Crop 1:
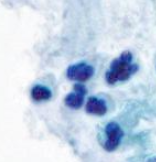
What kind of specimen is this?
Cervical Pap test under the microscope.
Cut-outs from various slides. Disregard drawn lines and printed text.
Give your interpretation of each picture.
The finding here is neutrophil(s).
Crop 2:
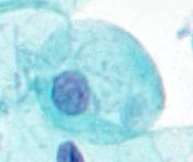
Squamous metaplasia. Category: non-neoplastic finding.
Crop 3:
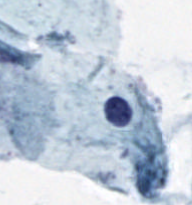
Seen here: intermediate squamous cell(s) (category: normal cellular component).
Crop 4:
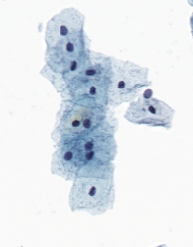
Intermediate squamous cell(s). Category: normal cellular component.
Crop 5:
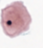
The finding here is superficial squamous cell(s).
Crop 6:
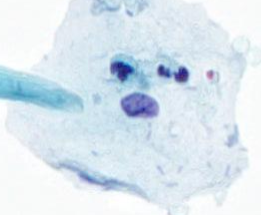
Interpretation: intermediate squamous cell(s).